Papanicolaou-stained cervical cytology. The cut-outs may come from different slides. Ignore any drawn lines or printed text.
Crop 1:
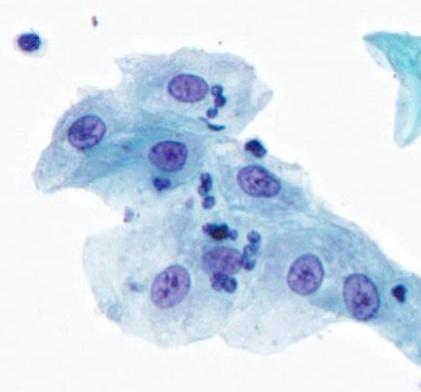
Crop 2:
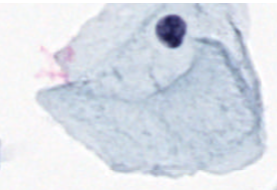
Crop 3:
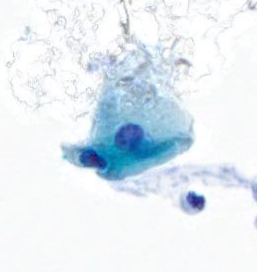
Crop 1: squamous cell(s) with repair
Crop 2: intermediate squamous cell(s)
Crop 3: intermediate squamous cell(s)